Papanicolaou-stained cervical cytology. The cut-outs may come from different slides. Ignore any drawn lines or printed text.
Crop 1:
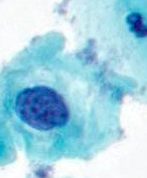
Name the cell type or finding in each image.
Low-grade squamous intraepithelial lesion (LSIL). Category: epithelial cell abnormality, squamous.
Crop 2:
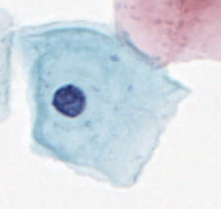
The finding here is intermediate squamous cell(s).
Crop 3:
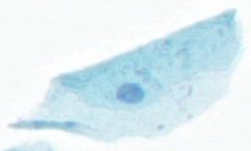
This shows intermediate squamous cell(s).
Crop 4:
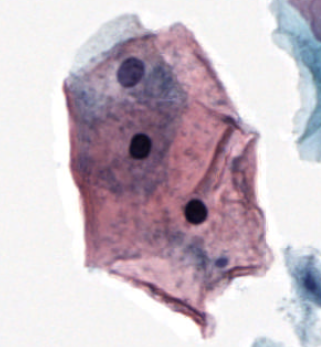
Read as Gardnerella vaginalis (shift in flora suggestive of bacterial vaginosis).